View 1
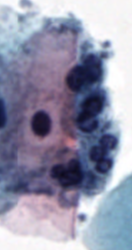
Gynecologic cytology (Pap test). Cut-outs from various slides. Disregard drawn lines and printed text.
Superficial squamous cell(s). Category: normal cellular component.
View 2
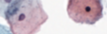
Superficial squamous cell(s).
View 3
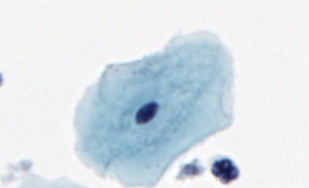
Superficial squamous cell(s). Category: normal cellular component.